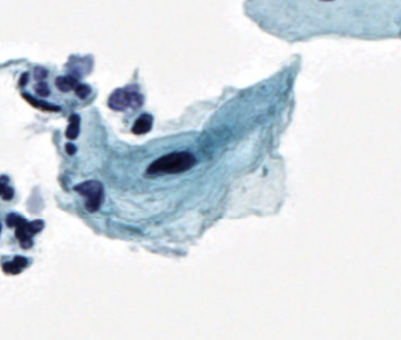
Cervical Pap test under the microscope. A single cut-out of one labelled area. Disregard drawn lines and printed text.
The finding here is intermediate squamous cell(s).